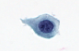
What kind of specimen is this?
Pap test, light microscopy.
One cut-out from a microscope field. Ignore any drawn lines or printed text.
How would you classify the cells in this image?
Read as ASC-H.